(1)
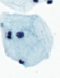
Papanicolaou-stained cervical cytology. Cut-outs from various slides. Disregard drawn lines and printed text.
This shows intermediate squamous cell(s).
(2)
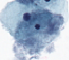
Read as Gardnerella vaginalis (shift in flora suggestive of bacterial vaginosis).
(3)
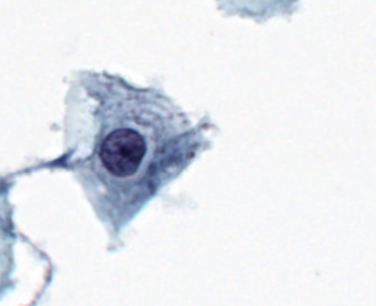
This shows ASC-US.
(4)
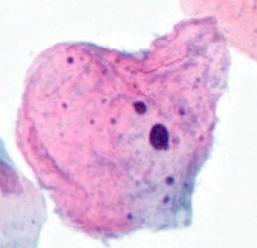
Interpretation: superficial squamous cell(s).
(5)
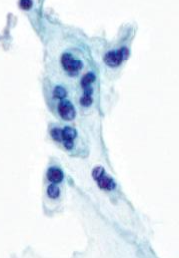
Read as neutrophil(s).
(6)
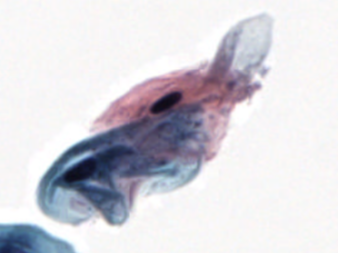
Seen here: superficial squamous cell(s) (category: normal cellular component).
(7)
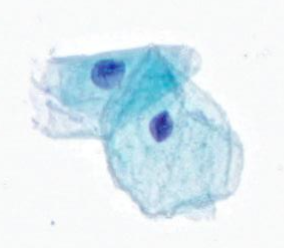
This shows intermediate squamous cell(s).
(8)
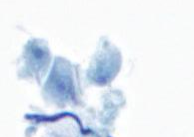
Trichomonas vaginalis.